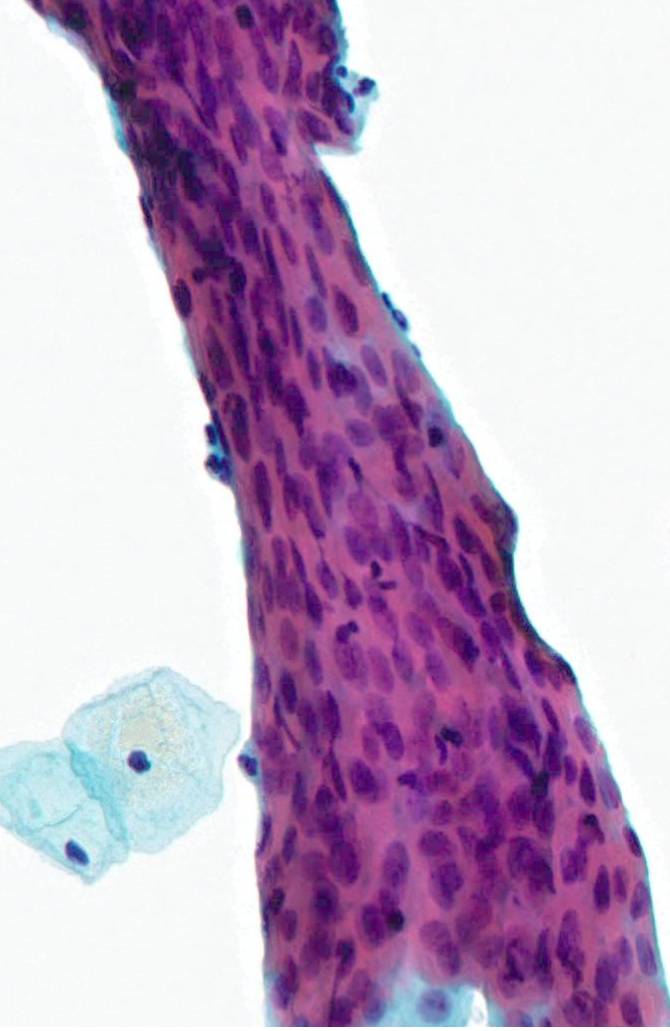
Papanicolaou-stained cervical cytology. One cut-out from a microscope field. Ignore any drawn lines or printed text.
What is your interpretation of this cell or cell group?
Squamous metaplasia.